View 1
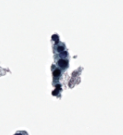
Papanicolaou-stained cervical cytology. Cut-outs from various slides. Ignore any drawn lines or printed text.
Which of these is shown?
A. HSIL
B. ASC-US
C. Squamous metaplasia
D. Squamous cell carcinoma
A. HSIL
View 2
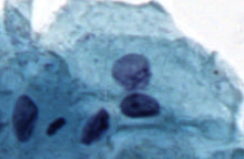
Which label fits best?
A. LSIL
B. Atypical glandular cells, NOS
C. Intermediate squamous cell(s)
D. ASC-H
C. Intermediate squamous cell(s)